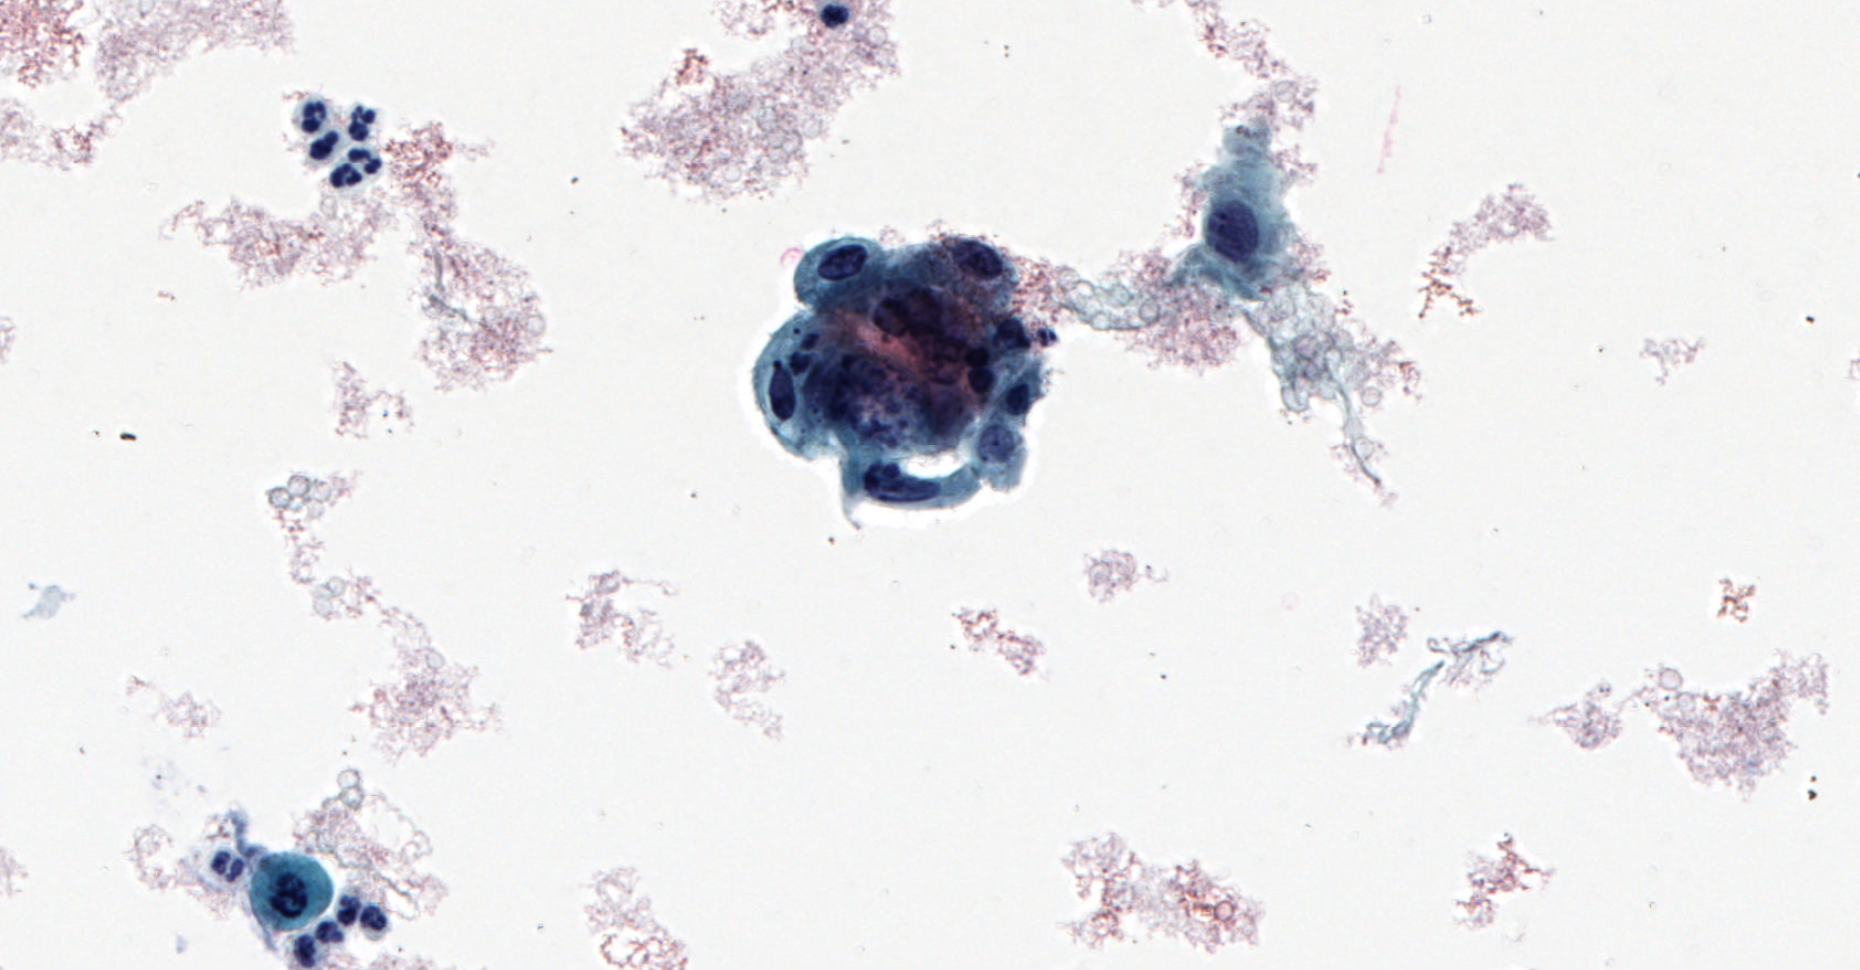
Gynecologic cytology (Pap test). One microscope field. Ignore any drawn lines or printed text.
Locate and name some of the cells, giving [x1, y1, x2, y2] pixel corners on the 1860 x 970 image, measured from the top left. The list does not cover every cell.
Atypical squamous cells of undetermined significance (ASC-US) at [179, 796, 418, 970]
Neutrophil(s) at [208, 74, 464, 287]